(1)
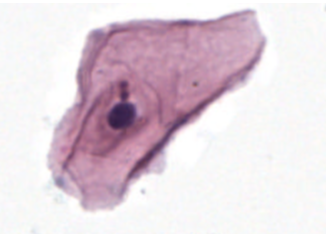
Gynecologic cytology (Pap test).
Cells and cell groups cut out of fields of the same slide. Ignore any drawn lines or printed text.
Superficial squamous cell(s).
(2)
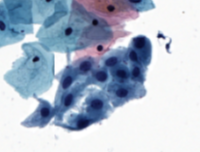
Interpretation: squamous metaplasia.